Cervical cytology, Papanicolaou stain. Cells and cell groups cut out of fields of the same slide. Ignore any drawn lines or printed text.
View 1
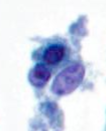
{"finding": "endocervical cell(s)", "category": "normal cellular component"}
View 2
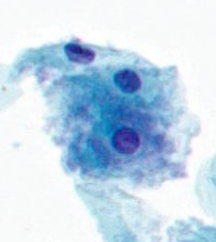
{"finding": "Gardnerella vaginalis", "category": "organism"}
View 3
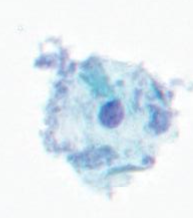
{"finding": "Gardnerella vaginalis", "category": "organism"}